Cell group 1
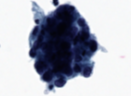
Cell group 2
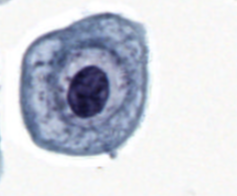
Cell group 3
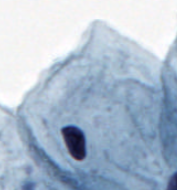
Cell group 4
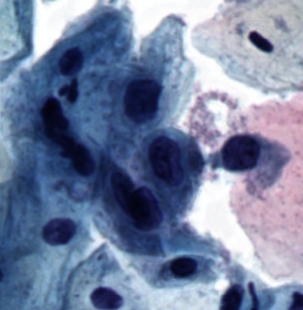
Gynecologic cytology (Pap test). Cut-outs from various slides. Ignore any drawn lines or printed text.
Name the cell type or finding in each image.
Cell group 1: atypical squamous cells, cannot exclude HSIL (ASC-H)
Cell group 2: ASC-US
Cell group 3: superficial squamous cell(s)
Cell group 4: squamous metaplasia